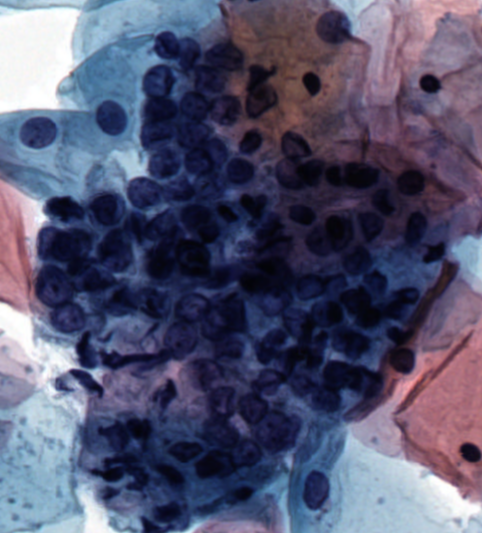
Pap test, light microscopy.
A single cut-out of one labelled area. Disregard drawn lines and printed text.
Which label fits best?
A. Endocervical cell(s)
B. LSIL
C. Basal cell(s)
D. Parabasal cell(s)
A. Endocervical cell(s)